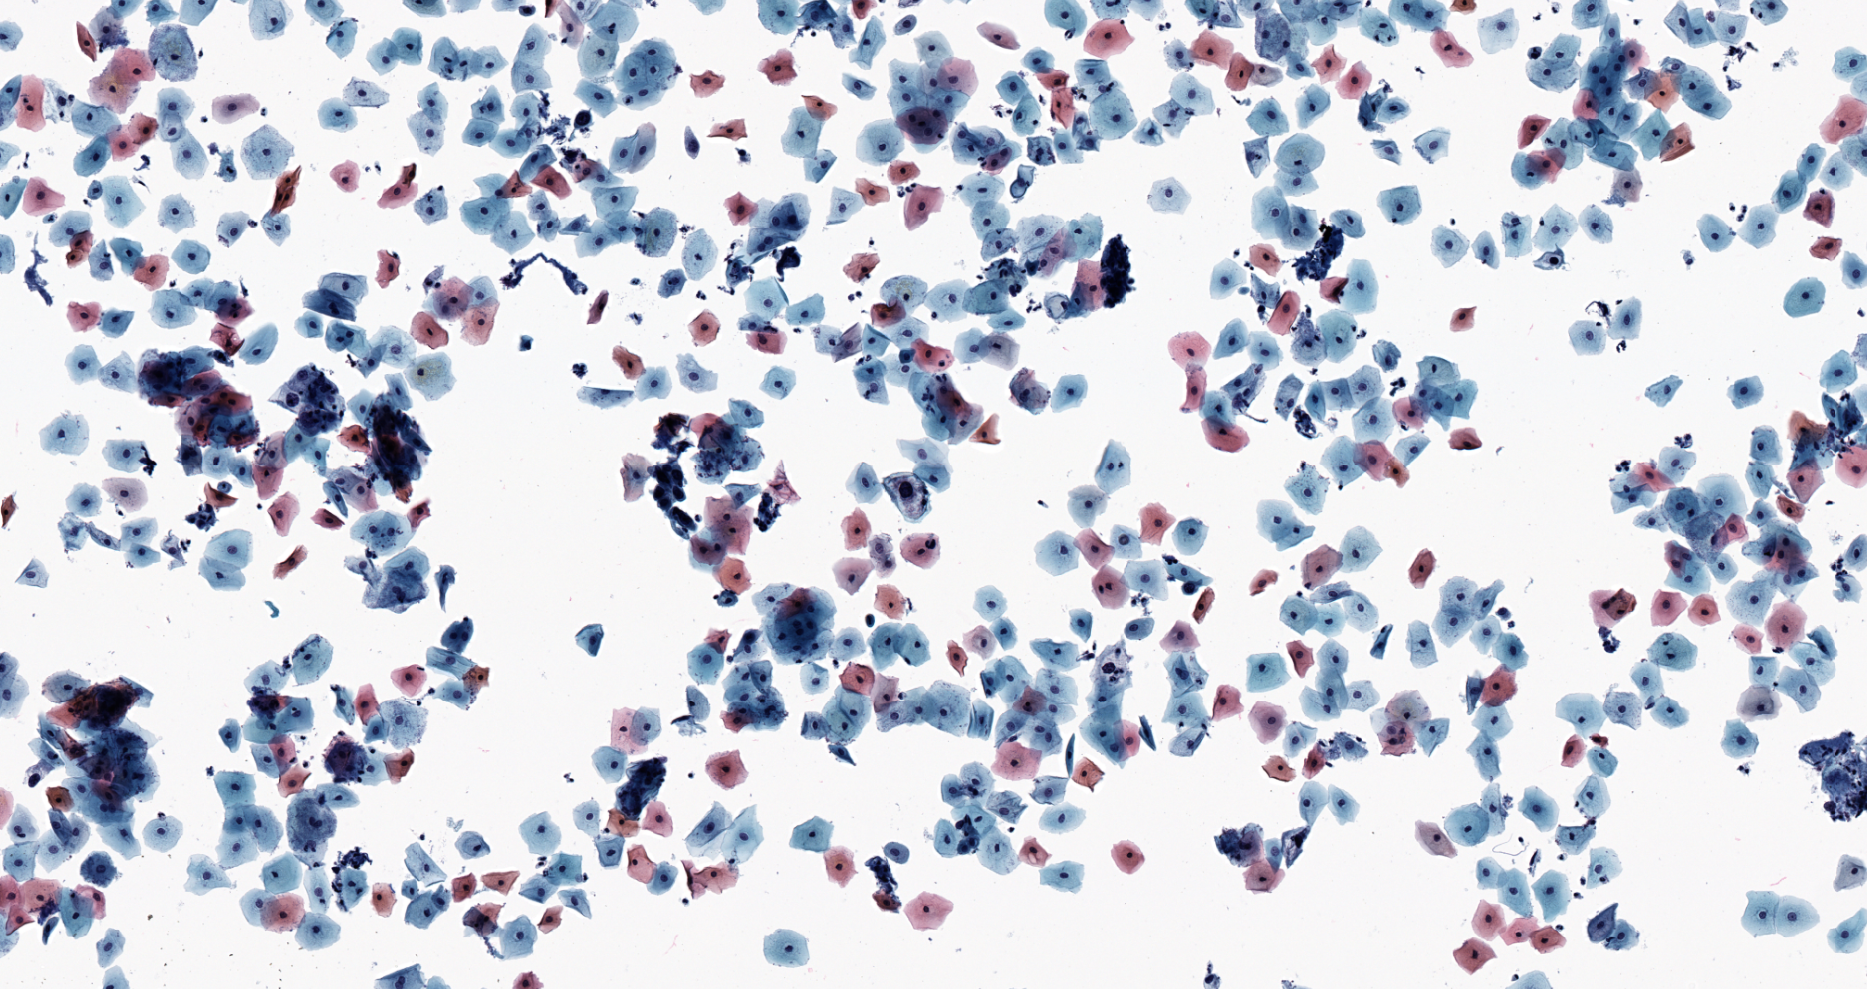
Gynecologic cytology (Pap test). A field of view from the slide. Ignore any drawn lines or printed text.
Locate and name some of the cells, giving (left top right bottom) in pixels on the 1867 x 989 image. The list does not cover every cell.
Low-grade squamous intraepithelial lesion (LSIL) at (267 345 323 423)
Low-grade squamous intraepithelial lesion (LSIL) at (871 467 936 522)